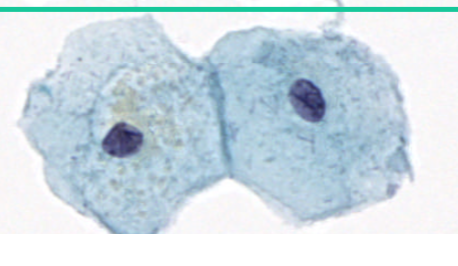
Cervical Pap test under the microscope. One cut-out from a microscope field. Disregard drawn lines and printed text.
Finding: intermediate squamous cell(s)
Category: normal cellular component